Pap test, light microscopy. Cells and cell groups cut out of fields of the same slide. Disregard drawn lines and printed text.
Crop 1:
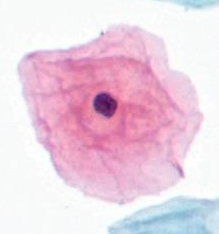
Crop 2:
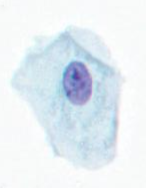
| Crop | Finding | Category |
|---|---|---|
| 1 | superficial squamous cell(s) | normal cellular component |
| 2 | intermediate squamous cell(s) | normal cellular component |